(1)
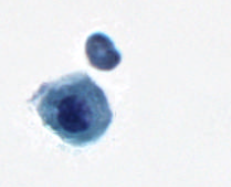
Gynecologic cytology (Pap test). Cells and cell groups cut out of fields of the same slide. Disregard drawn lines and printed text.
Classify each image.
Interpretation: squamous cell(s) with repair.
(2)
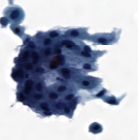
Seen here: parabasal cell(s) (category: normal cellular component).
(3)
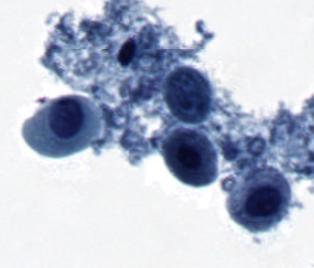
Parabasal cell(s). Category: normal cellular component.
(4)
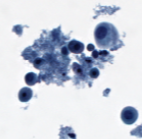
Interpretation: atypical squamous cells, cannot exclude HSIL (ASC-H).
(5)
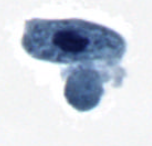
Read as parabasal cell(s).